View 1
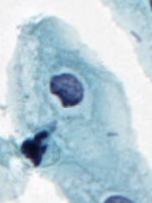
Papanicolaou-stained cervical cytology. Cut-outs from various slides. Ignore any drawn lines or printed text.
This shows intermediate squamous cell(s).
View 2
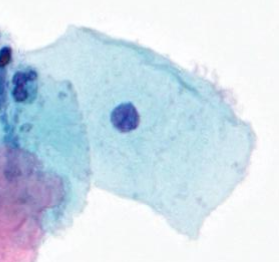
This shows intermediate squamous cell(s).
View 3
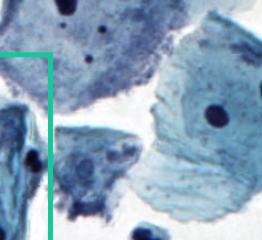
This shows intermediate squamous cell(s).
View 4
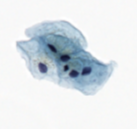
Read as intermediate squamous cell(s).
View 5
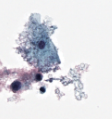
Shift in flora suggestive of bacterial vaginosis. Category: organism.